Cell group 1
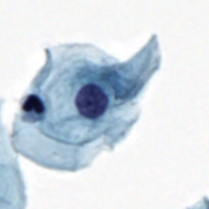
Papanicolaou-stained cervical cytology.
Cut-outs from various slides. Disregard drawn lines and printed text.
Parabasal cell(s). Category: normal cellular component.
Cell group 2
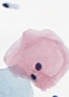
This shows superficial squamous cell(s).
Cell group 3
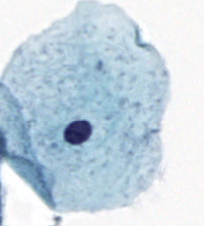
Read as superficial squamous cell(s).